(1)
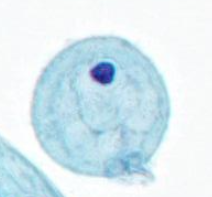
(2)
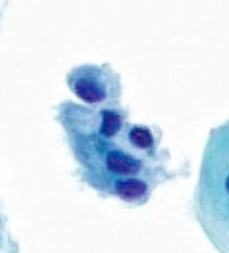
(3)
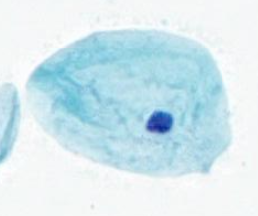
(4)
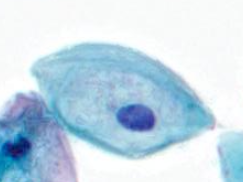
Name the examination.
Papanicolaou-stained cervical cytology.
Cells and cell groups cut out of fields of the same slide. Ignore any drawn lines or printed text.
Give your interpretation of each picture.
Image 1: intermediate squamous cell(s)
Image 2: endocervical cell(s)
Image 3: superficial squamous cell(s)
Image 4: intermediate squamous cell(s)